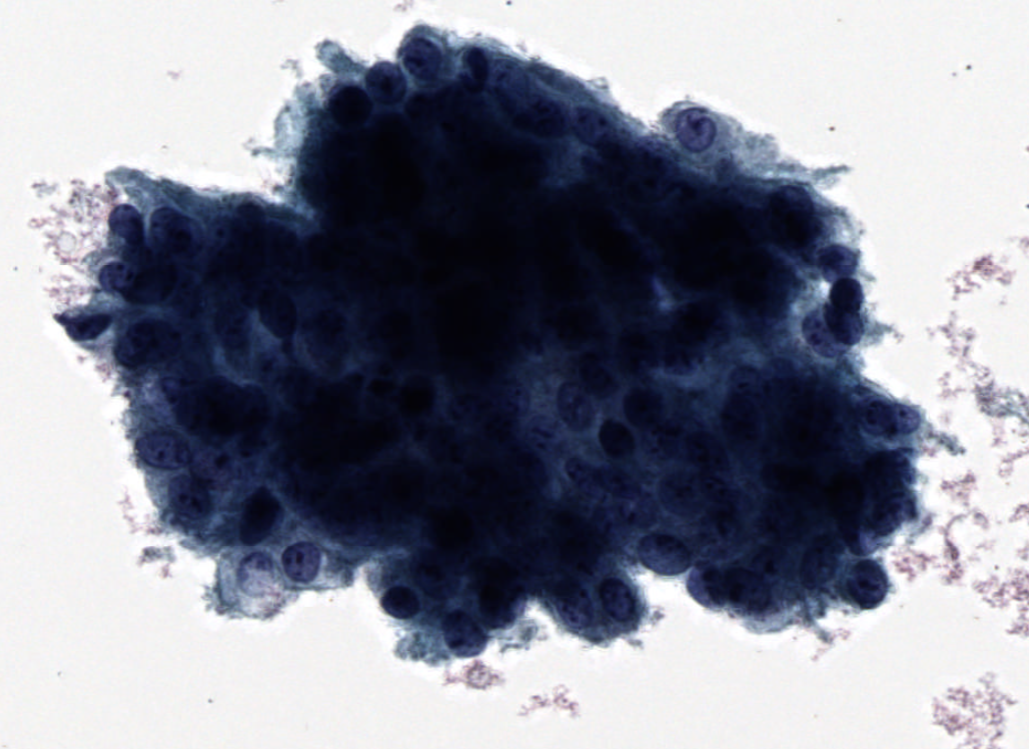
Gynecologic cytology (Pap test).
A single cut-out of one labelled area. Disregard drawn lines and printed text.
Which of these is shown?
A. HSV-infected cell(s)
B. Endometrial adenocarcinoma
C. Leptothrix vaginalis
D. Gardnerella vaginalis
B. Endometrial adenocarcinoma